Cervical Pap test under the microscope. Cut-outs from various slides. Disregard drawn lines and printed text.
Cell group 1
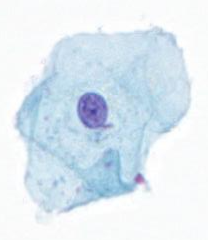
Interpretation: intermediate squamous cell(s).
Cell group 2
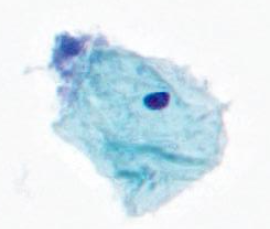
Read as superficial squamous cell(s).
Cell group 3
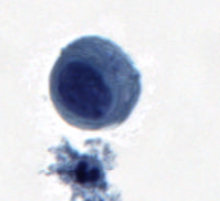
Atypical squamous cells, cannot exclude HSIL (ASC-H). Category: epithelial cell abnormality, squamous.
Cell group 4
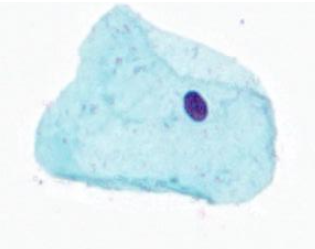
Superficial squamous cell(s). Category: normal cellular component.